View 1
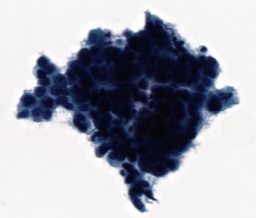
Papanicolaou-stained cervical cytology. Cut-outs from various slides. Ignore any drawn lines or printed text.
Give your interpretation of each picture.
ASC-H. Category: epithelial cell abnormality, squamous.
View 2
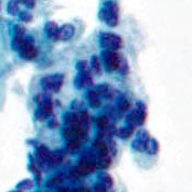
Interpretation: neutrophil(s).
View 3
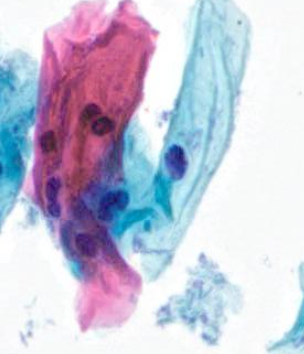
Superficial squamous cell(s). Category: normal cellular component.
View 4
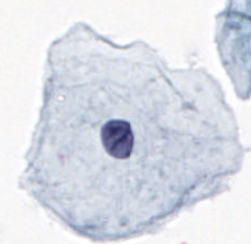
Interpretation: intermediate squamous cell(s).
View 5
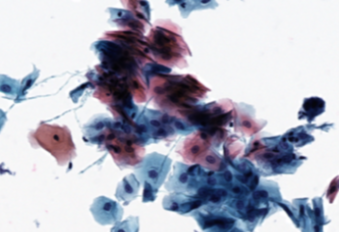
The finding here is fungal organisms morphologically consistent with Candida spp.
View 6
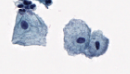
The finding here is intermediate squamous cell(s).
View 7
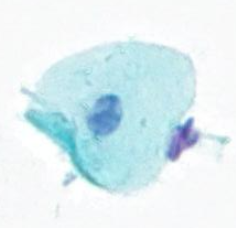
Intermediate squamous cell(s). Category: normal cellular component.
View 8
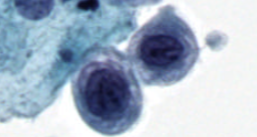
Squamous metaplasia.